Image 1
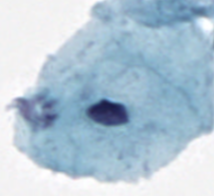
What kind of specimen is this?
Pap test, light microscopy.
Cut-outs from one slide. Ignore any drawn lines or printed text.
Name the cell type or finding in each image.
This shows intermediate squamous cell(s).
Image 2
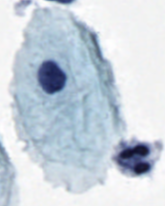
Interpretation: intermediate squamous cell(s).
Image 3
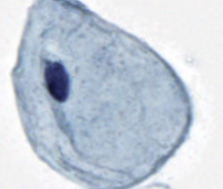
Intermediate squamous cell(s). Category: normal cellular component.
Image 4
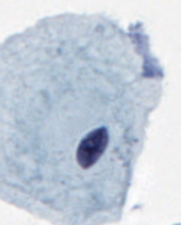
The finding here is intermediate squamous cell(s).
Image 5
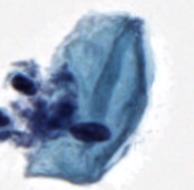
Superficial squamous cell(s).
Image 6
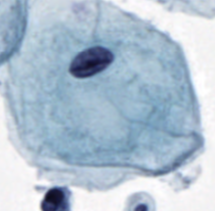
Seen here: intermediate squamous cell(s) (category: normal cellular component).